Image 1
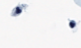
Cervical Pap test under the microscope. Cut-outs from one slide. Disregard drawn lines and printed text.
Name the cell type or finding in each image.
Neutrophil(s).
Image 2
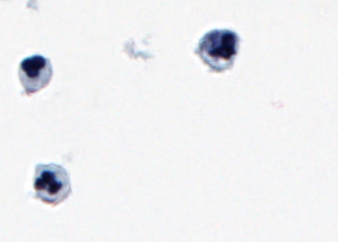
Interpretation: neutrophil(s).
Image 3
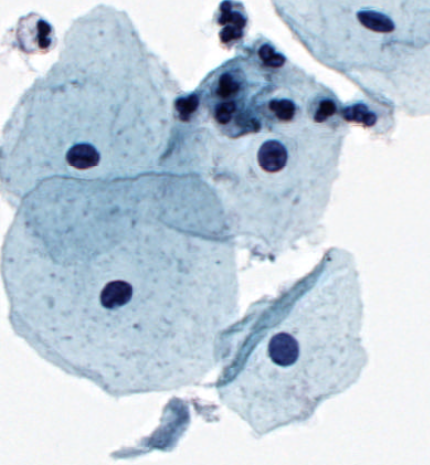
This shows intermediate squamous cell(s).
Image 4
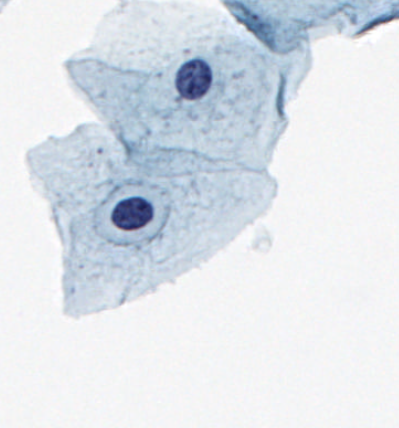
Read as intermediate squamous cell(s).
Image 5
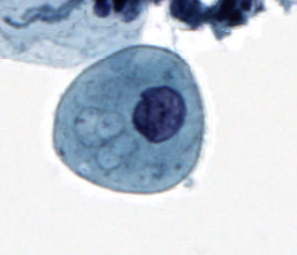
Seen here: parabasal cell(s) (category: normal cellular component).